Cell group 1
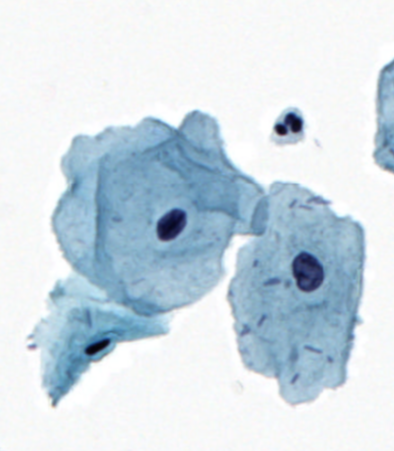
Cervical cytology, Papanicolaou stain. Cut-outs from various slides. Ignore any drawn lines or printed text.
{"finding": "intermediate squamous cell(s)", "category": "normal cellular component"}
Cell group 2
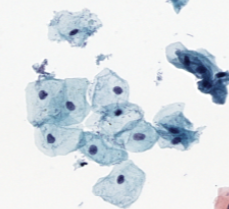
{"finding": "intermediate squamous cell(s)", "category": "normal cellular component"}
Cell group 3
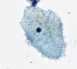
{"finding": "Gardnerella vaginalis", "category": "organism"}
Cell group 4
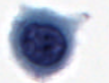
{"finding": "ASC-H", "category": "epithelial cell abnormality, squamous"}
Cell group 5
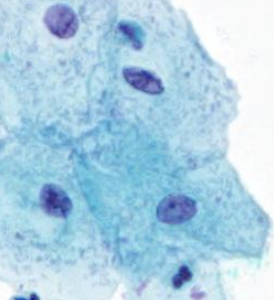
{"finding": "Gardnerella vaginalis", "category": "organism"}
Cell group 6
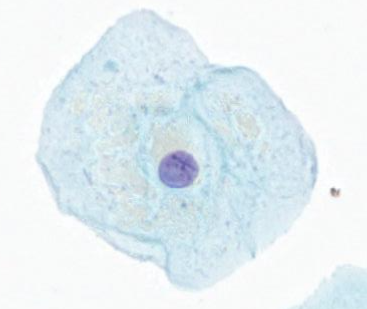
{"finding": "intermediate squamous cell(s)", "category": "normal cellular component"}
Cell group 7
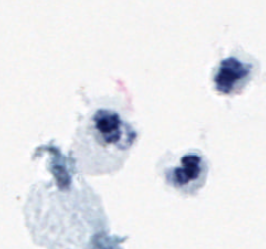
{"finding": "neutrophil(s)"}
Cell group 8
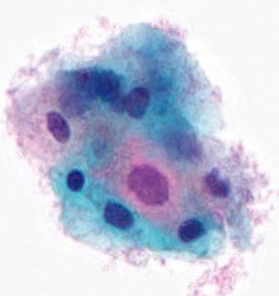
{"finding": "LSIL", "category": "epithelial cell abnormality, squamous"}